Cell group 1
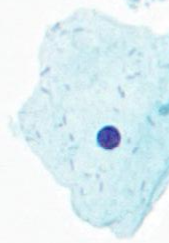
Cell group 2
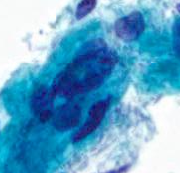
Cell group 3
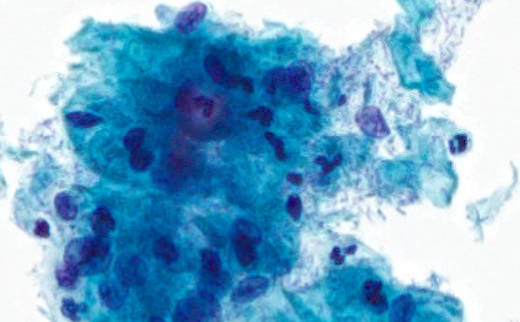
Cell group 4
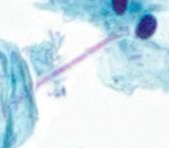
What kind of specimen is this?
Cervical cytology, Papanicolaou stain.
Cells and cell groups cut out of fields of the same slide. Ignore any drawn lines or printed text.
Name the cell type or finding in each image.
Cell group 1: superficial squamous cell(s)
Cell group 2: HSV-infected cell(s)
Cell group 3: intermediate squamous cell(s)
Cell group 4: fungal organisms morphologically consistent with Candida spp.